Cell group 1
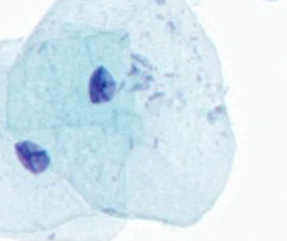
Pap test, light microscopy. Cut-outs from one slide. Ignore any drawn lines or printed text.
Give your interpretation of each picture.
This shows intermediate squamous cell(s).
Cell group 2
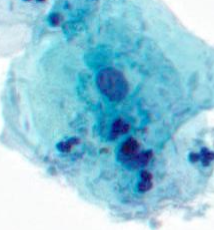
Interpretation: intermediate squamous cell(s).